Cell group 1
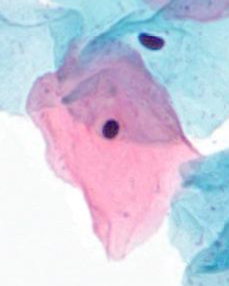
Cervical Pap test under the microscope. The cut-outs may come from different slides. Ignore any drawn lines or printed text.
Seen here: superficial squamous cell(s) (category: normal cellular component).
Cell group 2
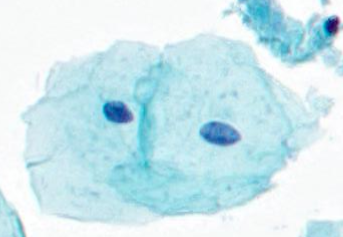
Seen here: intermediate squamous cell(s) (category: normal cellular component).
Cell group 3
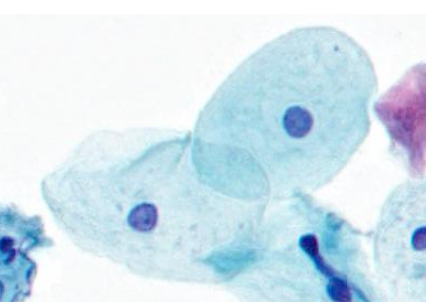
Seen here: intermediate squamous cell(s) (category: normal cellular component).
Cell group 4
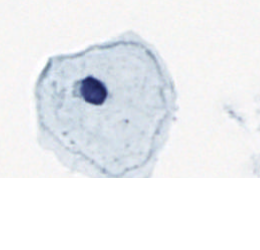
Seen here: intermediate squamous cell(s) (category: normal cellular component).
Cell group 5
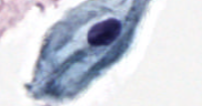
This shows ASC-US.
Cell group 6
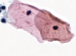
Superficial squamous cell(s). Category: normal cellular component.
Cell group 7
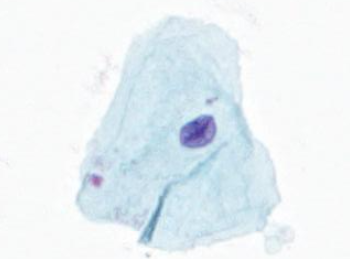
This shows intermediate squamous cell(s).
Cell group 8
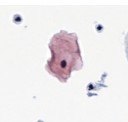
Seen here: superficial squamous cell(s) (category: normal cellular component).